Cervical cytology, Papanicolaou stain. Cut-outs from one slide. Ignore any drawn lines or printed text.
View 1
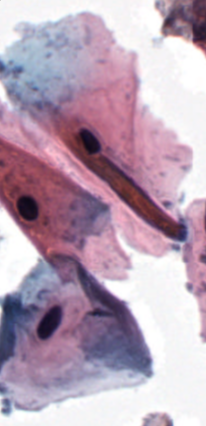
Seen here: superficial squamous cell(s) (category: normal cellular component).
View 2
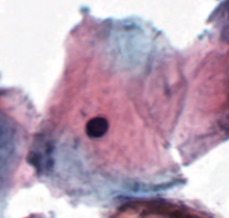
Superficial squamous cell(s). Category: normal cellular component.
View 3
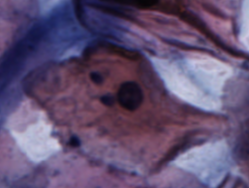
The finding here is superficial squamous cell(s).
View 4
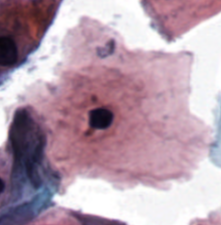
The finding here is superficial squamous cell(s).
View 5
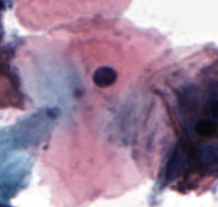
Interpretation: superficial squamous cell(s).